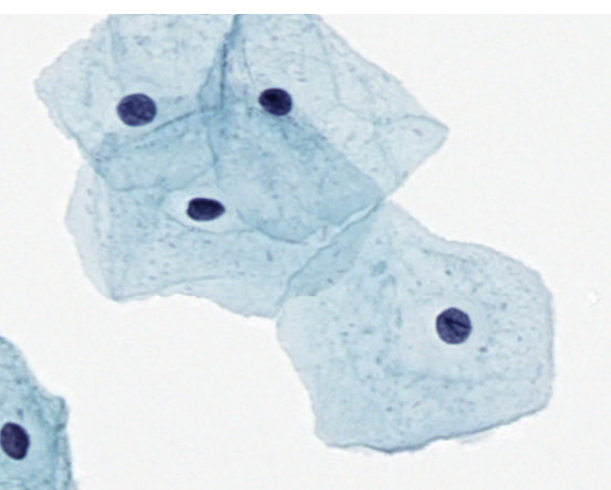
Pap test, light microscopy.
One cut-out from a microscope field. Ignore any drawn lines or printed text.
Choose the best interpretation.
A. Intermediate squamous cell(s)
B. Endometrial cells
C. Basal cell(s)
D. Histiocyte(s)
A. Intermediate squamous cell(s)